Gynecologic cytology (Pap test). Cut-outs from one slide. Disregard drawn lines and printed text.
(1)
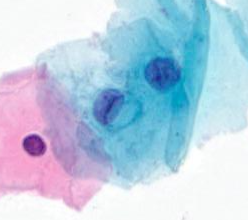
This shows intermediate squamous cell(s).
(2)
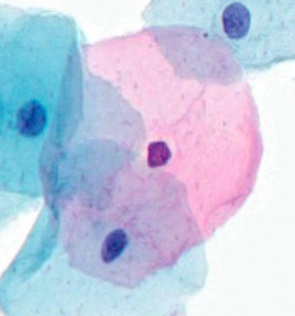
Read as superficial squamous cell(s).
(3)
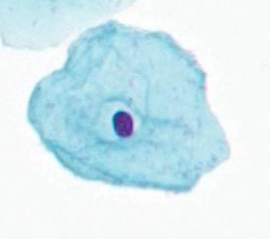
Interpretation: superficial squamous cell(s).
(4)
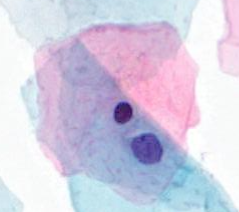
Superficial squamous cell(s).
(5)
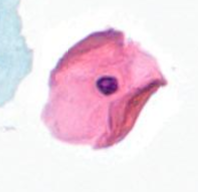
Superficial squamous cell(s). Category: normal cellular component.